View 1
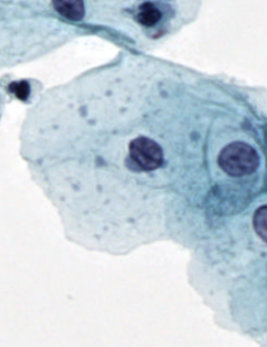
Gynecologic cytology (Pap test).
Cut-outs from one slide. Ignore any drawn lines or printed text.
The finding here is intermediate squamous cell(s).
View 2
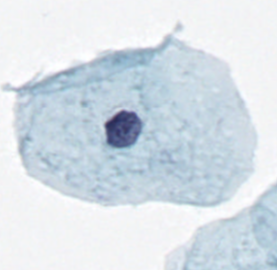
The finding here is intermediate squamous cell(s).